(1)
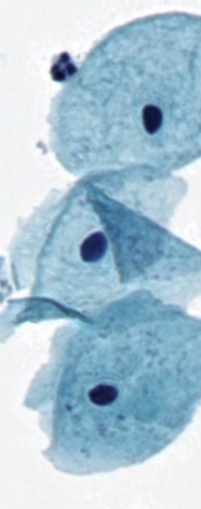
Cervical cytology, Papanicolaou stain.
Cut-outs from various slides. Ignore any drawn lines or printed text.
Finding: intermediate squamous cell(s)
Category: normal cellular component
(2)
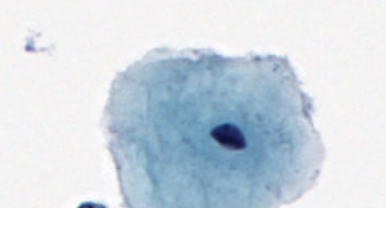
Finding: intermediate squamous cell(s)
Category: normal cellular component
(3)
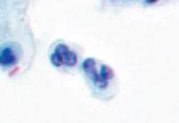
Finding: neutrophil(s)